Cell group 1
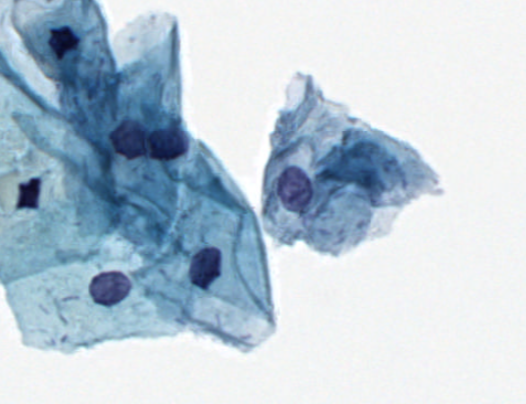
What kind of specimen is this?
Pap test, light microscopy.
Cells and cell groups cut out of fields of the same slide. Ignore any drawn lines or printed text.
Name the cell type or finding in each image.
Intermediate squamous cell(s).
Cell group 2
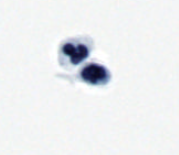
Read as neutrophil(s).
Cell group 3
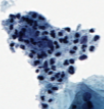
This shows neutrophil(s).
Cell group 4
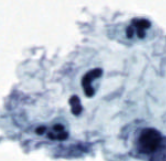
Neutrophil(s).
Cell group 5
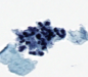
Interpretation: neutrophil(s).